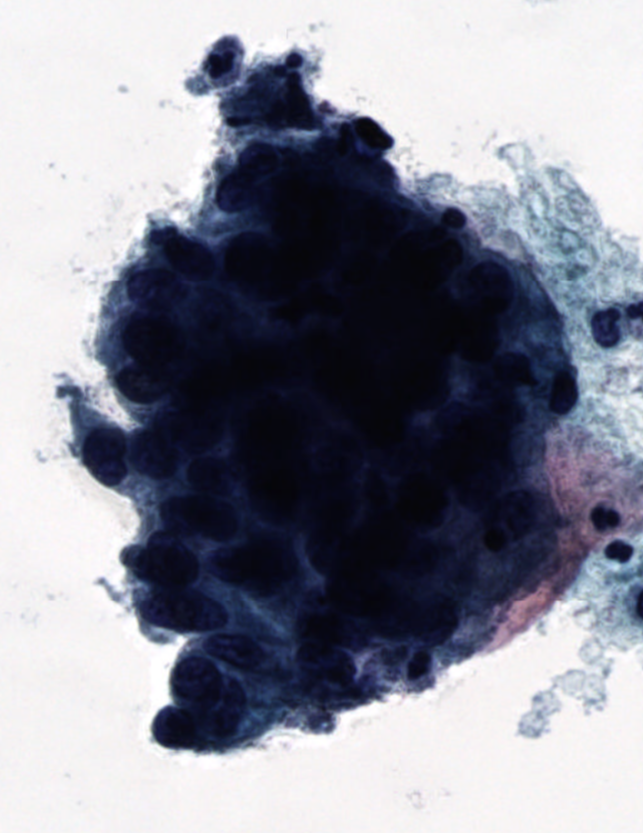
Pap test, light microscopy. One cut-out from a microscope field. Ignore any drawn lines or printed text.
Finding: atypical endocervical cells, not otherwise specified
Category: epithelial cell abnormality, glandular